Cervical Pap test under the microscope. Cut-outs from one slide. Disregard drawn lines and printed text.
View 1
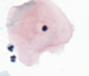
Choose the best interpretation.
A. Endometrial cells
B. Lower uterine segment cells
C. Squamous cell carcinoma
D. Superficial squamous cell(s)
D. Superficial squamous cell(s)
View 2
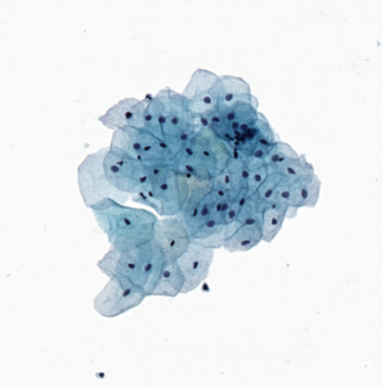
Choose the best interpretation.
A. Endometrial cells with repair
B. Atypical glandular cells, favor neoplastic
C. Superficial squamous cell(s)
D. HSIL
C. Superficial squamous cell(s)
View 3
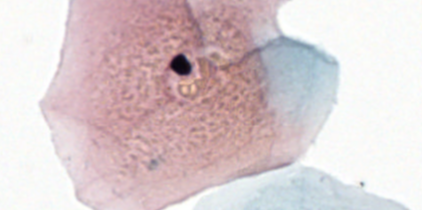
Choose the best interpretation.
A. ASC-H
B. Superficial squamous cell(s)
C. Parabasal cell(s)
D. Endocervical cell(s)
B. Superficial squamous cell(s)